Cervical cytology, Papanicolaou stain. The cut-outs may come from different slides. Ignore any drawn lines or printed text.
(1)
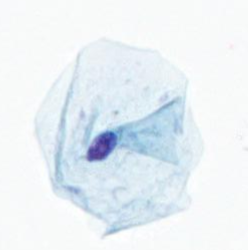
ASC-US. Category: epithelial cell abnormality, squamous.
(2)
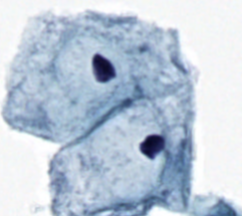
The finding here is superficial squamous cell(s).
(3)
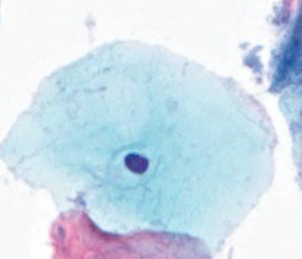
Interpretation: superficial squamous cell(s).
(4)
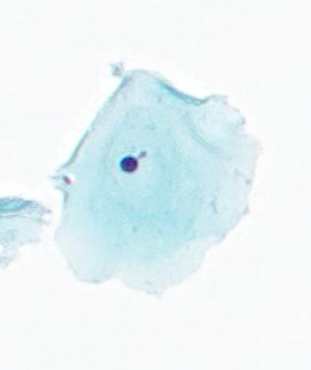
Seen here: superficial squamous cell(s) (category: normal cellular component).
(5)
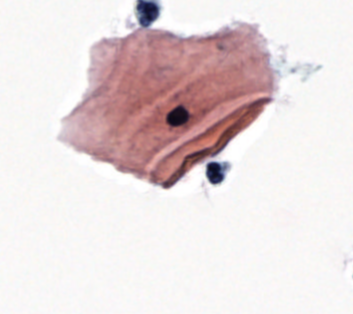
Superficial squamous cell(s). Category: normal cellular component.